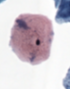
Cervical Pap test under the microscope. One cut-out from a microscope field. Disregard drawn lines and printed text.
Superficial squamous cell(s).